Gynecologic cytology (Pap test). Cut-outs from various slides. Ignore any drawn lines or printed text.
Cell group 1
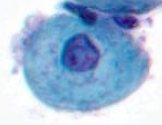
The finding here is atypical squamous cells, cannot exclude HSIL (ASC-H).
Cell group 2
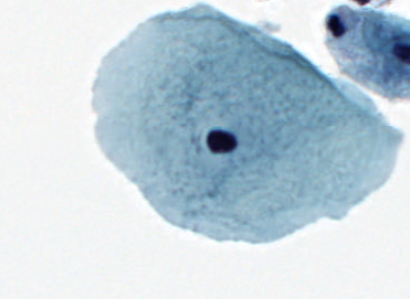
This shows superficial squamous cell(s).